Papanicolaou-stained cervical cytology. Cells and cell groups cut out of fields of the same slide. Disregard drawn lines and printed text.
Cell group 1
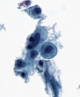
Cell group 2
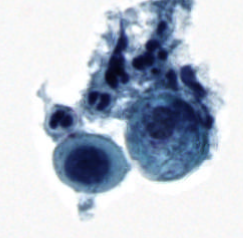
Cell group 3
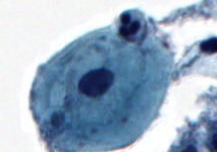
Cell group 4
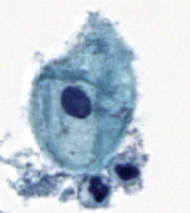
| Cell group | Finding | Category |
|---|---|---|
| 1 | parabasal cell(s) | normal cellular component |
| 2 | parabasal cell(s) | normal cellular component |
| 3 | intermediate squamous cell(s) | normal cellular component |
| 4 | intermediate squamous cell(s) | normal cellular component |